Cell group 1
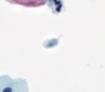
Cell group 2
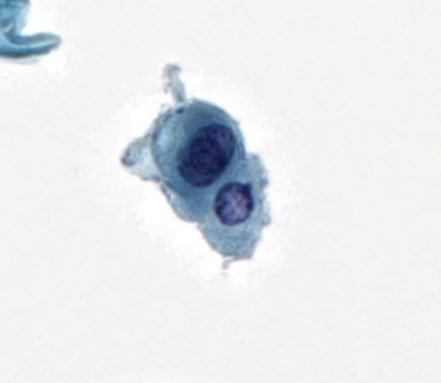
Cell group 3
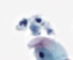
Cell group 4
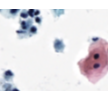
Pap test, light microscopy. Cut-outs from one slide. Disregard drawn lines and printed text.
{"cell_group_1": "Trichomonas vaginalis", "cell_group_2": "parabasal cell(s)", "cell_group_3": "Trichomonas vaginalis", "cell_group_4": "Trichomonas vaginalis"}